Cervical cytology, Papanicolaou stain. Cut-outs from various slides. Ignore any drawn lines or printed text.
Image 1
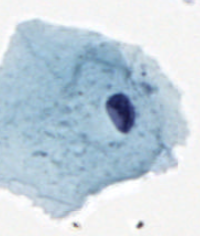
Intermediate squamous cell(s).
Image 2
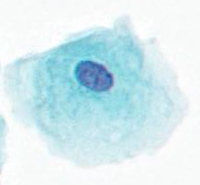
Interpretation: intermediate squamous cell(s).
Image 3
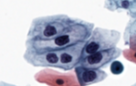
Interpretation: low-grade squamous intraepithelial lesion (LSIL).
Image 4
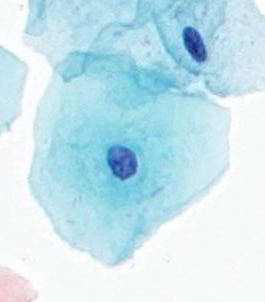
Interpretation: intermediate squamous cell(s).
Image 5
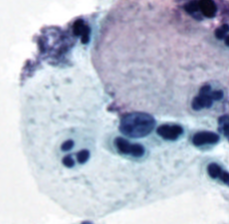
This shows intermediate squamous cell(s).